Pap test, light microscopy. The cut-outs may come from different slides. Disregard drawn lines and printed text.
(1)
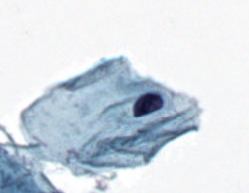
Finding: superficial squamous cell(s)
Category: normal cellular component
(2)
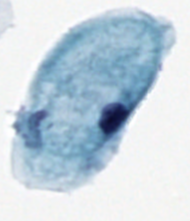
Finding: intermediate squamous cell(s)
Category: normal cellular component
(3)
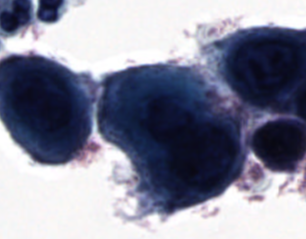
Finding: cell(s) infected with herpes simplex virus (HSV)
Category: organism
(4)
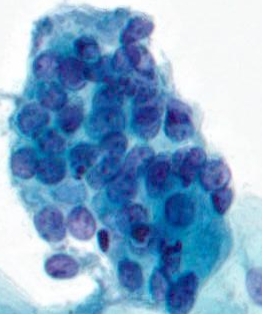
Finding: endocervical cell(s)
Category: normal cellular component
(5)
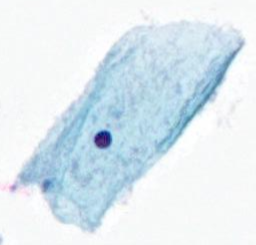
Finding: superficial squamous cell(s)
Category: normal cellular component